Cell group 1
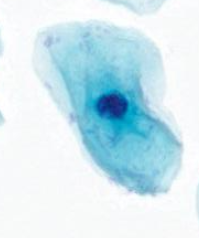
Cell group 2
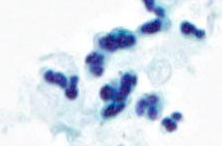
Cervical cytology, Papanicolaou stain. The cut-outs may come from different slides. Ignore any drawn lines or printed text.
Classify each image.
Cell group 1: superficial squamous cell(s)
Cell group 2: neutrophil(s)